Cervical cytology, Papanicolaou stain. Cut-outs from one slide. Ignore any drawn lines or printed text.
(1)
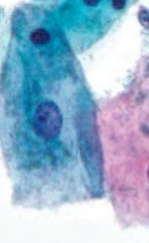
The finding here is Gardnerella vaginalis (shift in flora suggestive of bacterial vaginosis).
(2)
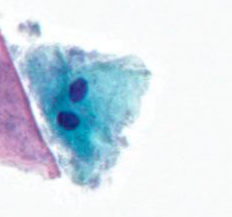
Interpretation: Gardnerella vaginalis (shift in flora suggestive of bacterial vaginosis).
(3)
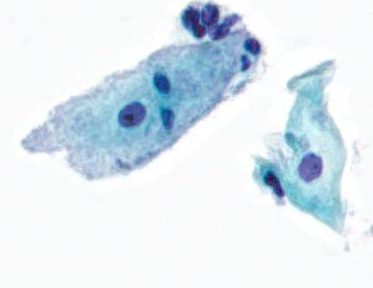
Gardnerella vaginalis (shift in flora suggestive of bacterial vaginosis). Category: organism.